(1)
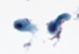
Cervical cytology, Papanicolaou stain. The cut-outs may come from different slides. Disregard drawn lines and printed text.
Finding: squamous metaplasia
Category: non-neoplastic finding
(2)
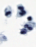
Finding: neutrophil(s)
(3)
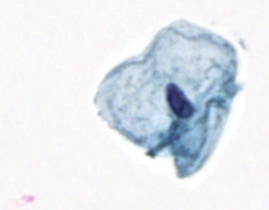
Finding: intermediate squamous cell(s)
Category: normal cellular component
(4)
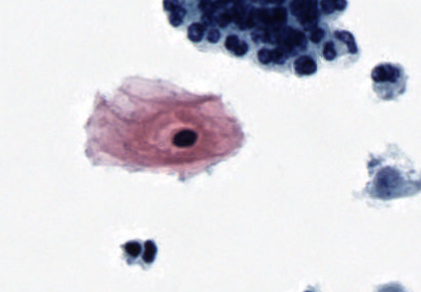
Finding: superficial squamous cell(s)
Category: normal cellular component